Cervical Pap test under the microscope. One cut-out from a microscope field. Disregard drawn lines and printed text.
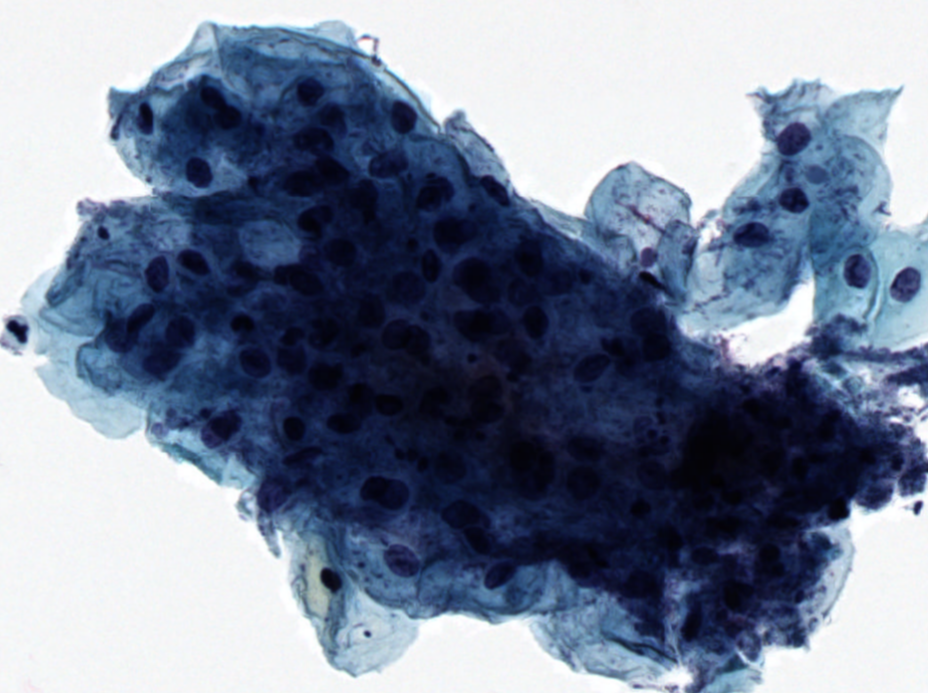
Intermediate squamous cell(s). Category: normal cellular component.